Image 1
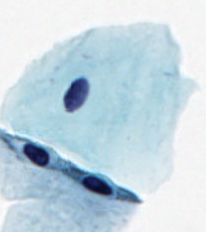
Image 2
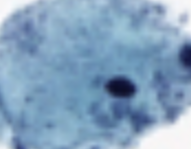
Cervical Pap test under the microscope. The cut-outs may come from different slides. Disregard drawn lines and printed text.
Image 1: intermediate squamous cell(s)
Image 2: Gardnerella vaginalis